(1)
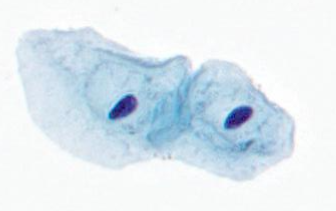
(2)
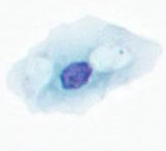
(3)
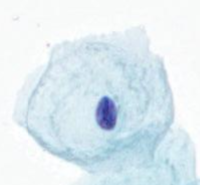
Cervical cytology, Papanicolaou stain.
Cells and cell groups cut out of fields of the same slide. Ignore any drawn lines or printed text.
Image 1: superficial squamous cell(s)
Image 2: intermediate squamous cell(s)
Image 3: intermediate squamous cell(s)